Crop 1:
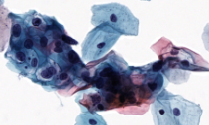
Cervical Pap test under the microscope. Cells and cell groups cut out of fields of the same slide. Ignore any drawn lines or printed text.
{"finding": "LSIL", "category": "epithelial cell abnormality, squamous"}
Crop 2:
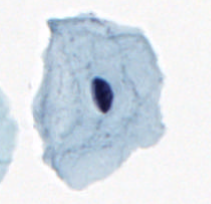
{"finding": "intermediate squamous cell(s)", "category": "normal cellular component"}
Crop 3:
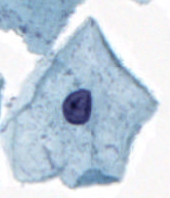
{"finding": "intermediate squamous cell(s)", "category": "normal cellular component"}
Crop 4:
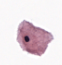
{"finding": "superficial squamous cell(s)", "category": "normal cellular component"}